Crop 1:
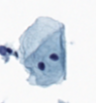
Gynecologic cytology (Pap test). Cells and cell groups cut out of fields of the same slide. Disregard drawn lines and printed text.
{"finding": "superficial squamous cell(s)", "category": "normal cellular component"}
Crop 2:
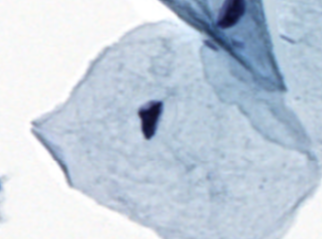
{"finding": "superficial squamous cell(s)", "category": "normal cellular component"}
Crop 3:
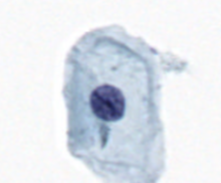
{"finding": "intermediate squamous cell(s)", "category": "normal cellular component"}
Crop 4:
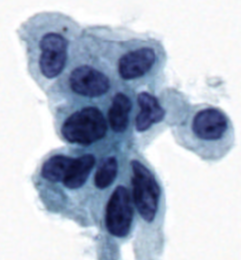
{"finding": "HSIL", "category": "epithelial cell abnormality, squamous"}
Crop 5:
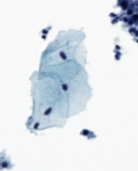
{"finding": "superficial squamous cell(s)", "category": "normal cellular component"}